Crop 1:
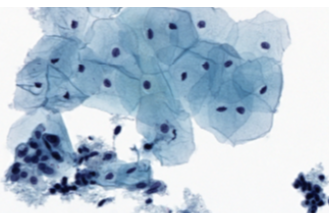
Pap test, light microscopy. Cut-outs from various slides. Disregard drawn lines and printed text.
Superficial squamous cell(s).
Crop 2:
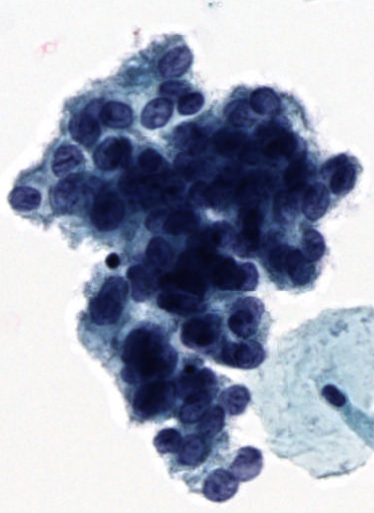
High-grade squamous intraepithelial lesion (HSIL). Category: epithelial cell abnormality, squamous.
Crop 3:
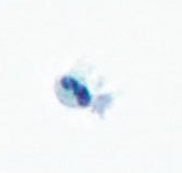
Read as neutrophil(s).
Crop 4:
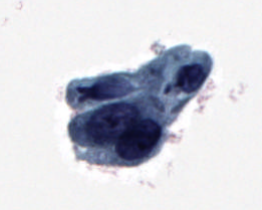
Atypical endocervical cells, not otherwise specified.
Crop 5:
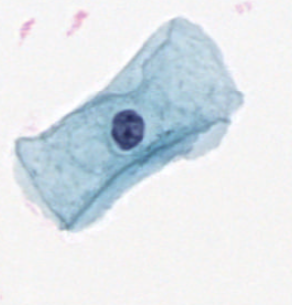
Interpretation: intermediate squamous cell(s).
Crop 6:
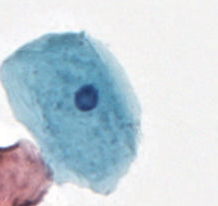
The finding here is intermediate squamous cell(s).